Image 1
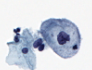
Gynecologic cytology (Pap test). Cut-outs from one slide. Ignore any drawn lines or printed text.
Finding: low-grade squamous intraepithelial lesion (LSIL)
Category: epithelial cell abnormality, squamous
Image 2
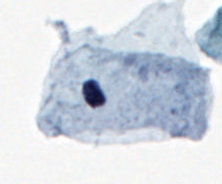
Finding: superficial squamous cell(s)
Category: normal cellular component
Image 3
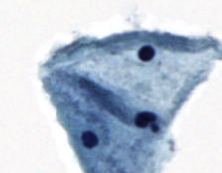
Finding: superficial squamous cell(s)
Category: normal cellular component
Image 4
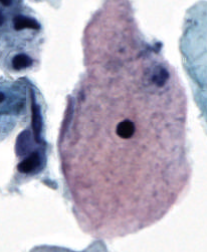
Finding: superficial squamous cell(s)
Category: normal cellular component
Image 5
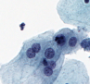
Finding: low-grade squamous intraepithelial lesion (LSIL)
Category: epithelial cell abnormality, squamous
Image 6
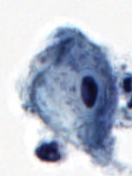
Finding: superficial squamous cell(s)
Category: normal cellular component